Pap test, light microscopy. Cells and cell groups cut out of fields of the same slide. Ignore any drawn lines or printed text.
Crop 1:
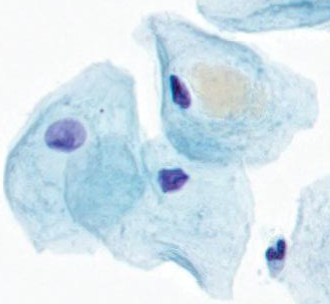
Intermediate squamous cell(s).
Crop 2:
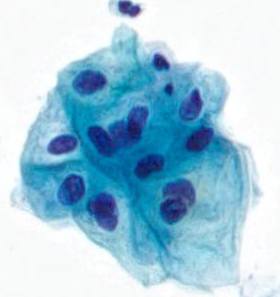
Interpretation: atypical squamous cells of undetermined significance (ASC-US).
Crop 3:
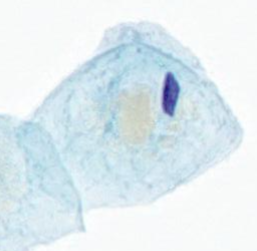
Interpretation: superficial squamous cell(s).
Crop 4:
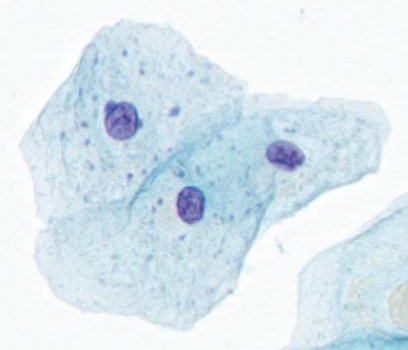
Read as intermediate squamous cell(s).
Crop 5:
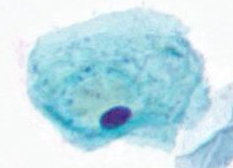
Seen here: superficial squamous cell(s) (category: normal cellular component).
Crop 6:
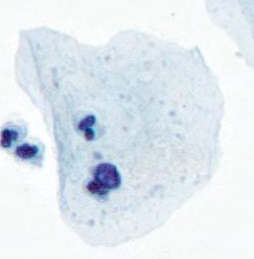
This shows superficial squamous cell(s).
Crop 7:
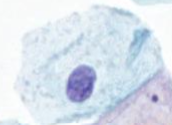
The finding here is intermediate squamous cell(s).
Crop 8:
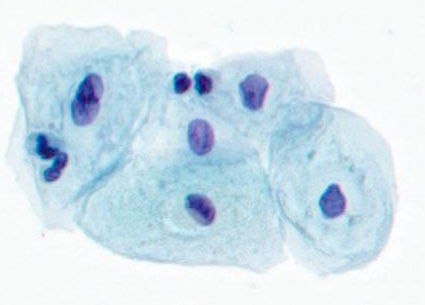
Seen here: intermediate squamous cell(s) (category: normal cellular component).